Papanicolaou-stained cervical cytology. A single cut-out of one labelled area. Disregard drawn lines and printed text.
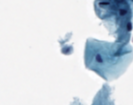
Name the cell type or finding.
Read as Trichomonas vaginalis.